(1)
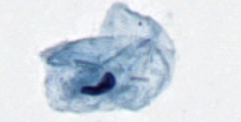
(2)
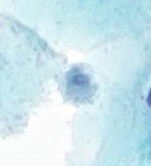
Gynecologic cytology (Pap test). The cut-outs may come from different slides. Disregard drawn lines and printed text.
Image 1: intermediate squamous cell(s)
Image 2: Trichomonas vaginalis